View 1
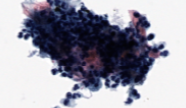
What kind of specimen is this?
Gynecologic cytology (Pap test).
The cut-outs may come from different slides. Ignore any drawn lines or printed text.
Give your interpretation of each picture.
This shows polymorphonuclear neutrophil(s).
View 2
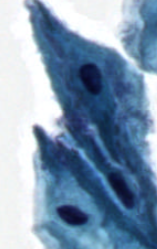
Intermediate squamous cell(s). Category: normal cellular component.